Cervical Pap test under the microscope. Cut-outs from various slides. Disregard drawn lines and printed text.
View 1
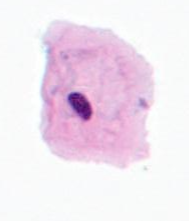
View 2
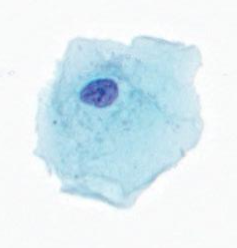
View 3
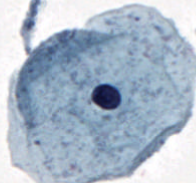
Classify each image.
View 1: superficial squamous cell(s)
View 2: intermediate squamous cell(s)
View 3: intermediate squamous cell(s)